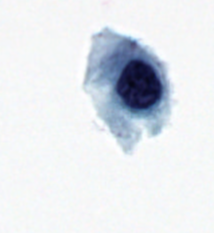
Pap test, light microscopy.
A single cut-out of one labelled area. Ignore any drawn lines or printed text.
This shows atypical squamous cells, cannot exclude HSIL (ASC-H).